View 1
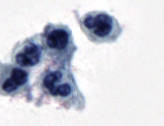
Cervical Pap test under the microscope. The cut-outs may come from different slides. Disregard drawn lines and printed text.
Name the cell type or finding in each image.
Read as polymorphonuclear neutrophil(s).
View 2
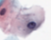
The finding here is squamous cell(s) with repair.